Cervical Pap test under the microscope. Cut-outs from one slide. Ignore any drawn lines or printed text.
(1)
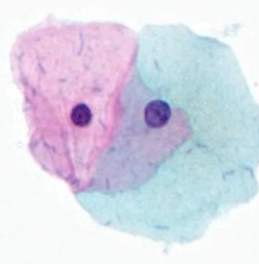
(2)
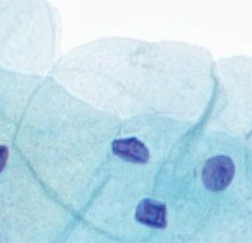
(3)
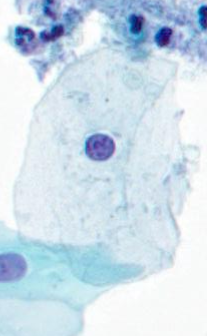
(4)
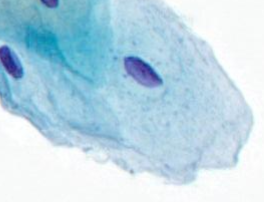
Image 1: superficial squamous cell(s)
Image 2: intermediate squamous cell(s)
Image 3: intermediate squamous cell(s)
Image 4: intermediate squamous cell(s)